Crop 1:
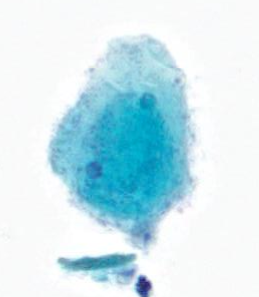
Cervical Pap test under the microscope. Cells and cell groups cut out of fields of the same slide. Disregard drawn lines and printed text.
{"finding": "Trichomonas vaginalis", "category": "organism"}
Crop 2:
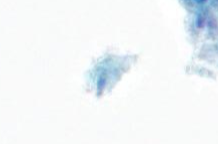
{"finding": "Trichomonas vaginalis", "category": "organism"}
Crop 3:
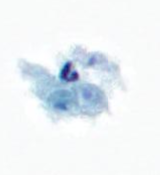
{"finding": "Trichomonas vaginalis", "category": "organism"}